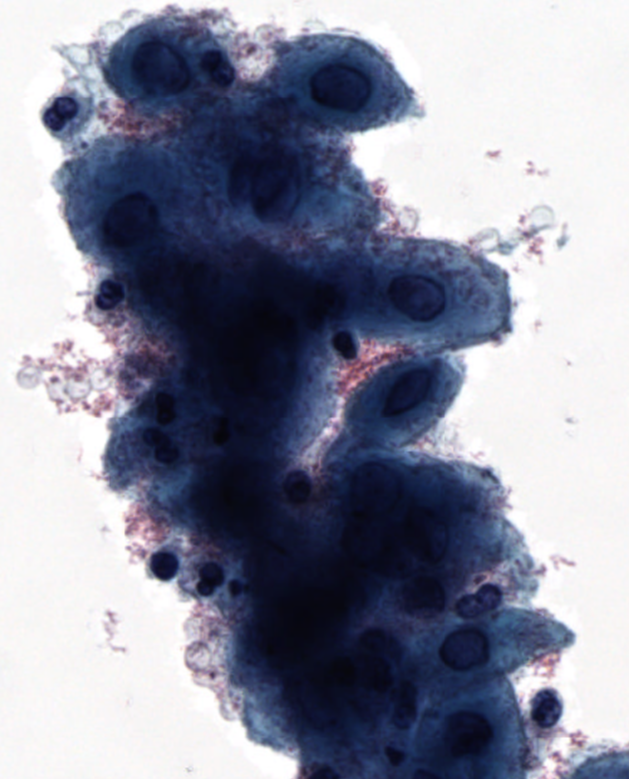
Cervical Pap test under the microscope.
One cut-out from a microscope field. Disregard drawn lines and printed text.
The finding here is HSV-infected cell(s).